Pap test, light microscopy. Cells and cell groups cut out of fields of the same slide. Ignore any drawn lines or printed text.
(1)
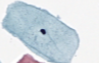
This shows superficial squamous cell(s).
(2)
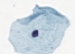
Superficial squamous cell(s). Category: normal cellular component.
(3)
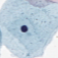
Seen here: superficial squamous cell(s) (category: normal cellular component).
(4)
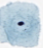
Superficial squamous cell(s). Category: normal cellular component.
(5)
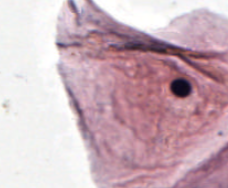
Interpretation: superficial squamous cell(s).